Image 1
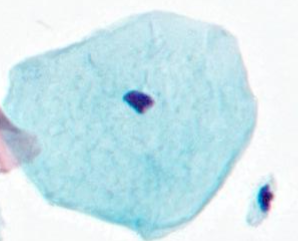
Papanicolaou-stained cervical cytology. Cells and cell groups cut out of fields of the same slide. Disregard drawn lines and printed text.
Finding: superficial squamous cell(s)
Category: normal cellular component
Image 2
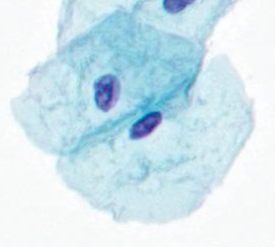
Finding: intermediate squamous cell(s)
Category: normal cellular component